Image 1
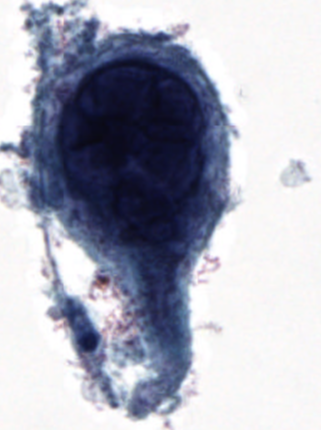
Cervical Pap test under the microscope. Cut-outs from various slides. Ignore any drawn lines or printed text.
Interpretation: cellular changes consistent with herpes simplex virus.
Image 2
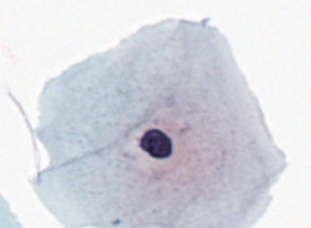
Superficial squamous cell(s).
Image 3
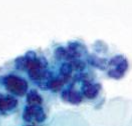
Polymorphonuclear neutrophil(s).
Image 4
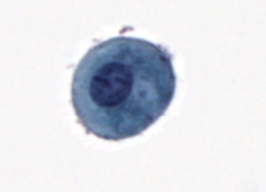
This shows squamous metaplasia.